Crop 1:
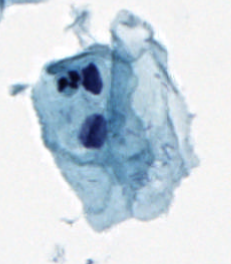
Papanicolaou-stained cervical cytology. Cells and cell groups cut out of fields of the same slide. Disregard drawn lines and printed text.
Seen here: intermediate squamous cell(s) (category: normal cellular component).
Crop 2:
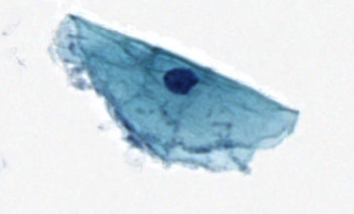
Intermediate squamous cell(s).
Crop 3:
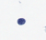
The finding here is lymphocyte(s).
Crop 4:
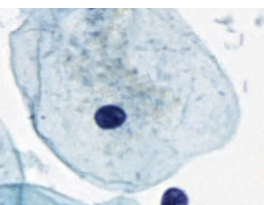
Seen here: intermediate squamous cell(s) (category: normal cellular component).